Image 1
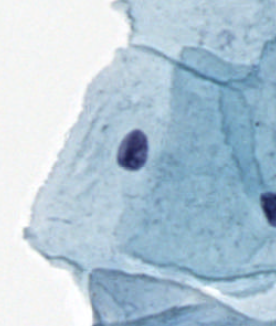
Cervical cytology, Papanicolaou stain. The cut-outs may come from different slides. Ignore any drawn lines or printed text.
Read as intermediate squamous cell(s).
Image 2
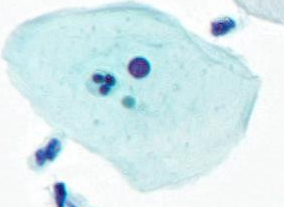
Superficial squamous cell(s). Category: normal cellular component.
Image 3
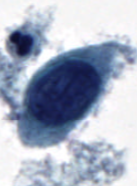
Seen here: atypical squamous cells, cannot exclude HSIL (ASC-H) (category: epithelial cell abnormality, squamous).
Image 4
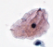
Superficial squamous cell(s).
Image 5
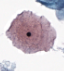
This shows superficial squamous cell(s).
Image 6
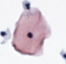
Superficial squamous cell(s).